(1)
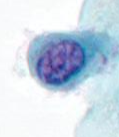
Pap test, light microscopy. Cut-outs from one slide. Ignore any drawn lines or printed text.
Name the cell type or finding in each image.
Interpretation: HSIL.
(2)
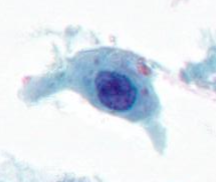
Read as ASC-H.
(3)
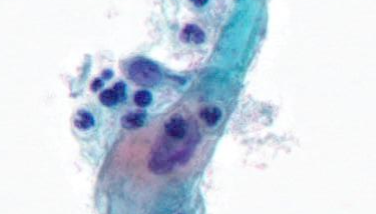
Seen here: squamous cell carcinoma (SCC) (category: epithelial cell abnormality, squamous).
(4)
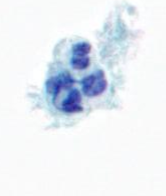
This shows polymorphonuclear neutrophil(s).
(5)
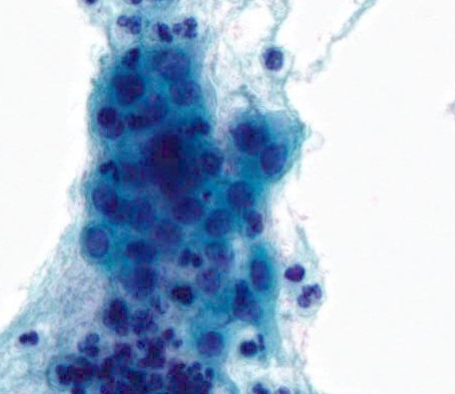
The finding here is squamous metaplasia.
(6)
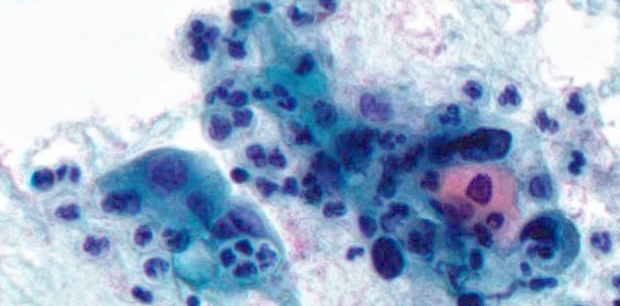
Squamous cell carcinoma (SCC).